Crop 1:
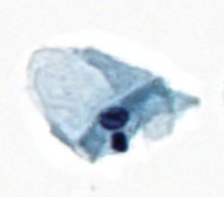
Cervical Pap test under the microscope.
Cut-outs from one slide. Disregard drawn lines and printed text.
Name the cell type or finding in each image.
The finding here is intermediate squamous cell(s).
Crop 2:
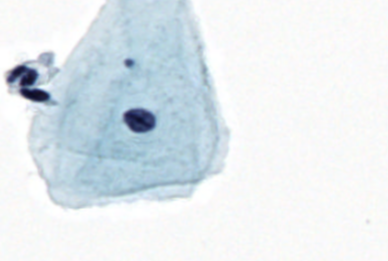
Seen here: intermediate squamous cell(s) (category: normal cellular component).
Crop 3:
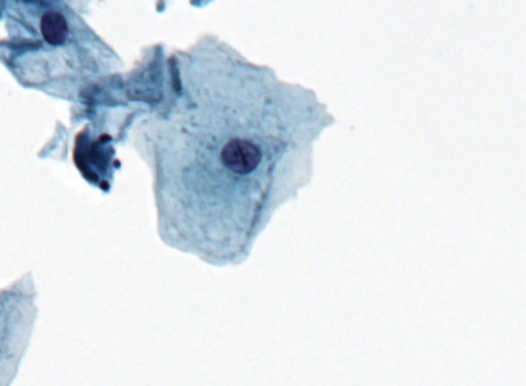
This shows squamous cell(s) with repair.
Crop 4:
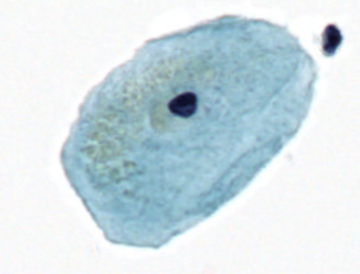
Interpretation: superficial squamous cell(s).